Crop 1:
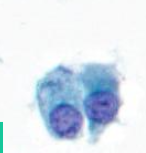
Pap test, light microscopy.
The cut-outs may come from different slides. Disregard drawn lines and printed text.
Seen here: endocervical cell(s) (category: normal cellular component).
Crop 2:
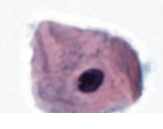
Superficial squamous cell(s).
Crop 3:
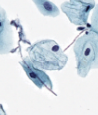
Seen here: Candida spp. (category: organism).
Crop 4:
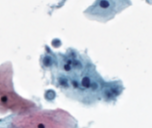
The finding here is Trichomonas vaginalis.
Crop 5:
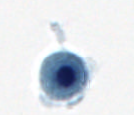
The finding here is parabasal cell(s).
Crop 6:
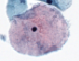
The finding here is shift in flora suggestive of bacterial vaginosis.
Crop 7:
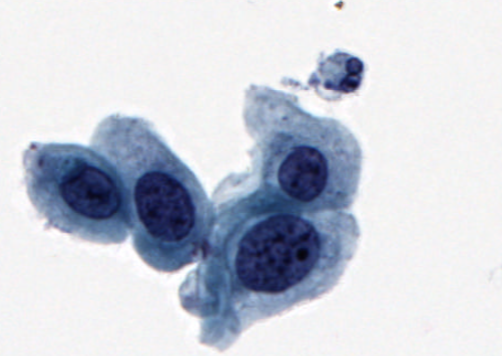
ASC-H.
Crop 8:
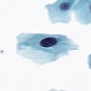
The finding here is ASC-US.